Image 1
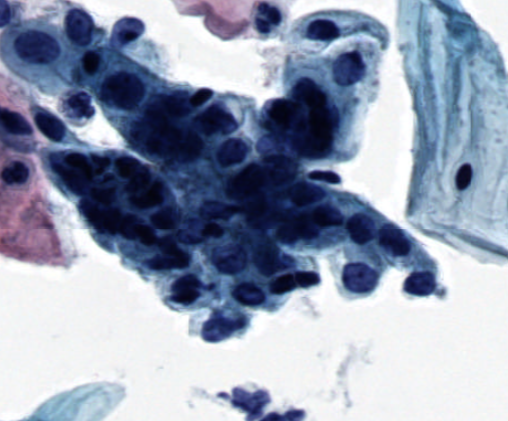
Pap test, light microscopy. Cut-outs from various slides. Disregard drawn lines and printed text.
This shows squamous metaplasia.
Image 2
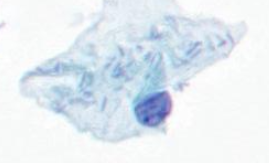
Seen here: intermediate squamous cell(s) (category: normal cellular component).
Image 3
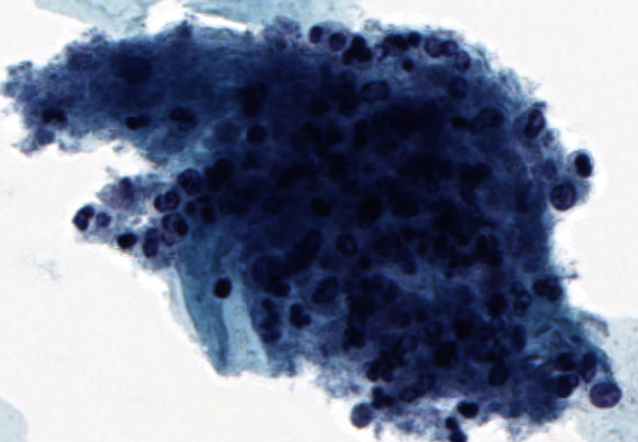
Atypical squamous cells, cannot exclude HSIL (ASC-H). Category: epithelial cell abnormality, squamous.
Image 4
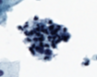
The finding here is neutrophil(s).
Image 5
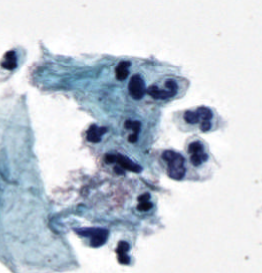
The finding here is neutrophil(s).